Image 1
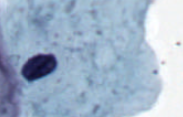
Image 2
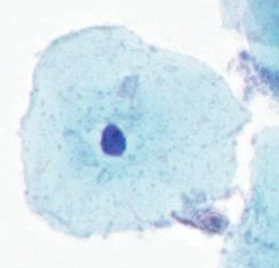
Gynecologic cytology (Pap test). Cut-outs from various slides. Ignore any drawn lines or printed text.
Image 1: intermediate squamous cell(s)
Image 2: intermediate squamous cell(s)